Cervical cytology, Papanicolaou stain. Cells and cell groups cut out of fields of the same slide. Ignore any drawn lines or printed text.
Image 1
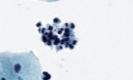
Read as polymorphonuclear neutrophil(s).
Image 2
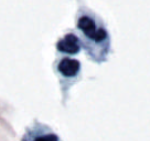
The finding here is polymorphonuclear neutrophil(s).
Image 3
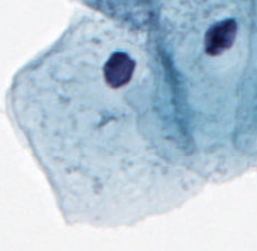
Interpretation: intermediate squamous cell(s).
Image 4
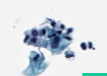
Read as polymorphonuclear neutrophil(s).
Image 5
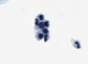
This shows polymorphonuclear neutrophil(s).